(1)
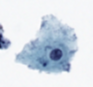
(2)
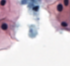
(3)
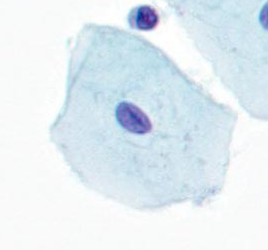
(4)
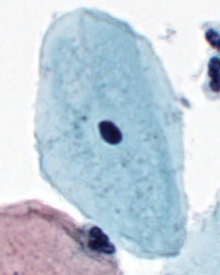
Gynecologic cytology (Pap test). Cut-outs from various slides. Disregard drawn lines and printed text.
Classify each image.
Image 1: shift in flora suggestive of bacterial vaginosis
Image 2: Trichomonas vaginalis
Image 3: intermediate squamous cell(s)
Image 4: superficial squamous cell(s)